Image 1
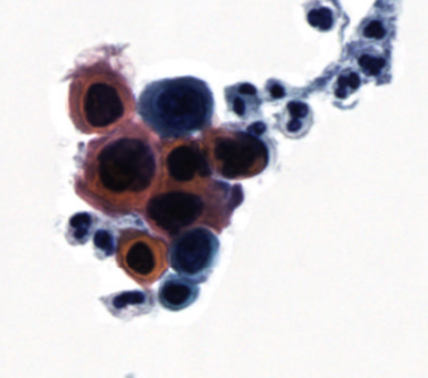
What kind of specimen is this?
Cervical cytology, Papanicolaou stain.
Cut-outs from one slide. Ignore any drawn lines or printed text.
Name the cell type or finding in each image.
The finding here is squamous cell carcinoma.
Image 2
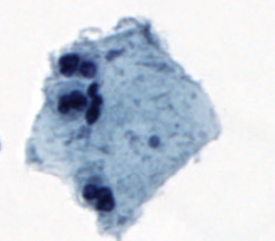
Interpretation: superficial squamous cell(s).